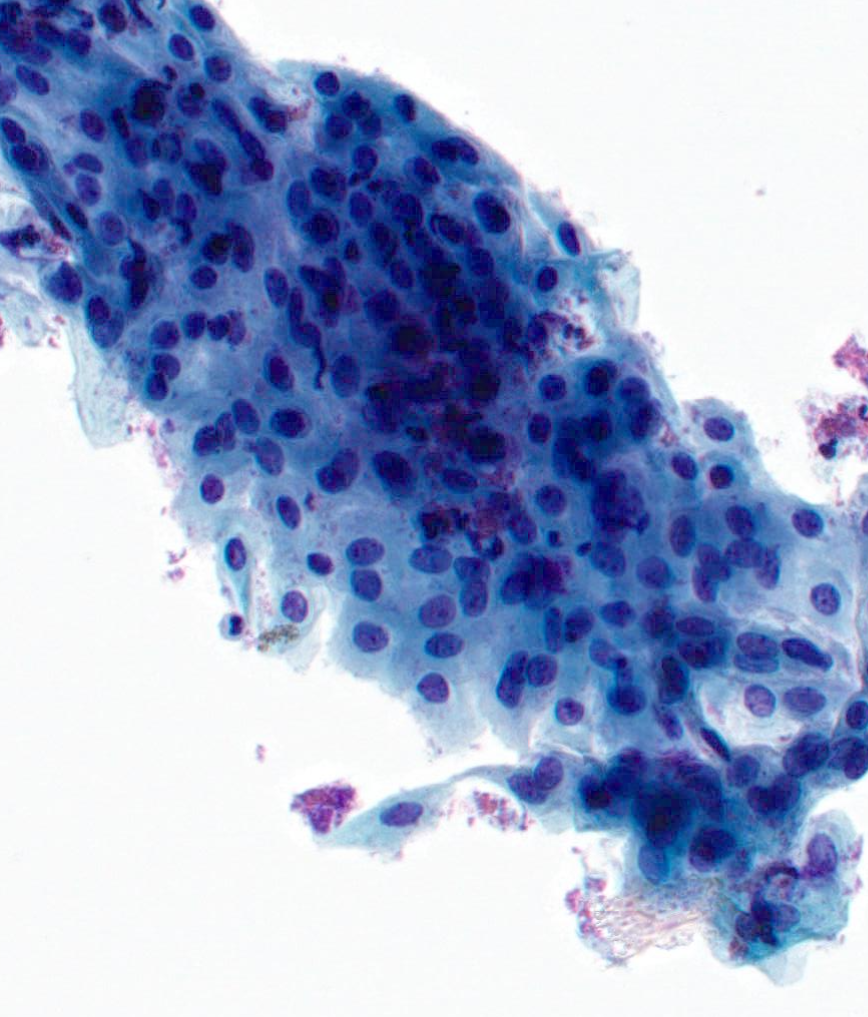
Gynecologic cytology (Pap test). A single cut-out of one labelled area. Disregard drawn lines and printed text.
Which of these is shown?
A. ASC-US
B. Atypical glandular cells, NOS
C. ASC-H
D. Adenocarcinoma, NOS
C. ASC-H